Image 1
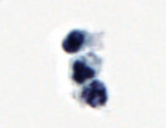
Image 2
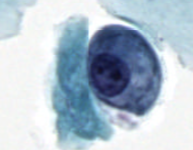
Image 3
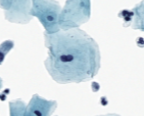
Cervical Pap test under the microscope.
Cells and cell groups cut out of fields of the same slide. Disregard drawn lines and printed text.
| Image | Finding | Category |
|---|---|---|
| 1 | neutrophil(s) | - |
| 2 | parabasal cell(s) | normal cellular component |
| 3 | intermediate squamous cell(s) | normal cellular component |